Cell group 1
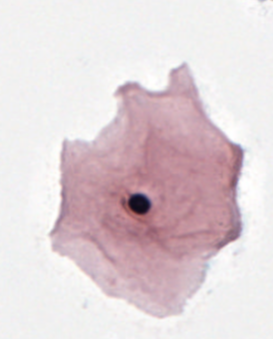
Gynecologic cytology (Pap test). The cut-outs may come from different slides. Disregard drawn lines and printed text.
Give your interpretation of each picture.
Interpretation: superficial squamous cell(s).
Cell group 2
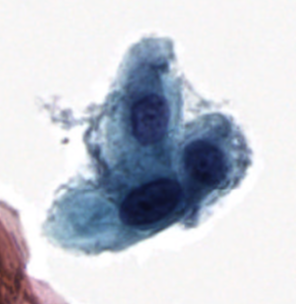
Interpretation: squamous metaplasia.
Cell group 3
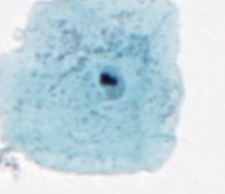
Interpretation: superficial squamous cell(s).
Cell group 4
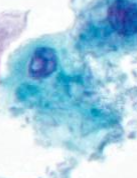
Read as shift in flora suggestive of bacterial vaginosis.
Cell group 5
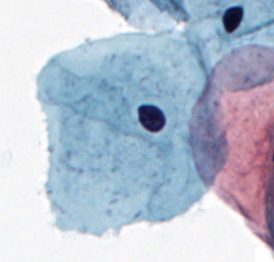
The finding here is intermediate squamous cell(s).
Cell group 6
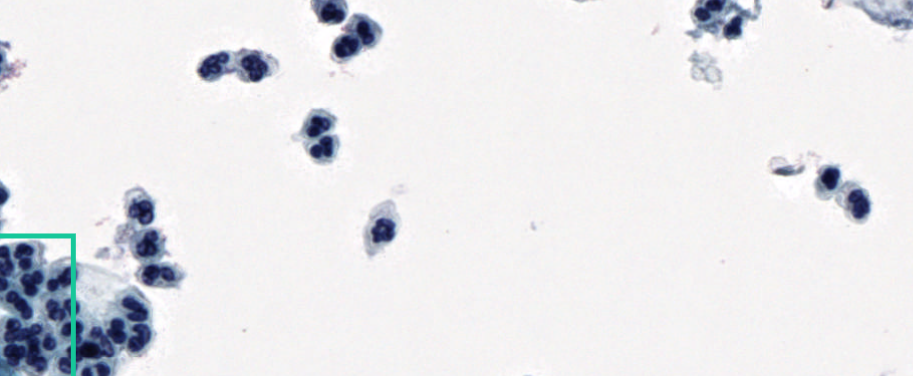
Read as neutrophil(s).